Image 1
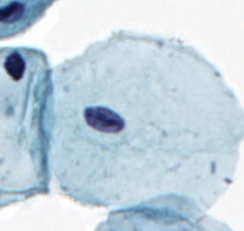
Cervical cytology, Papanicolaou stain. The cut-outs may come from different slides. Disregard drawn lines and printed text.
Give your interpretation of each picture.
Intermediate squamous cell(s). Category: normal cellular component.
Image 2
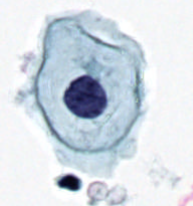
This shows intermediate squamous cell(s).
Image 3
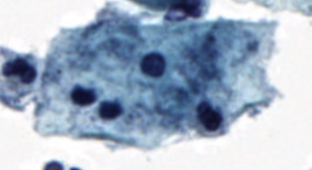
This shows Gardnerella vaginalis.
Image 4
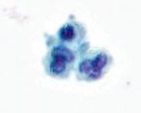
The finding here is polymorphonuclear neutrophil(s).
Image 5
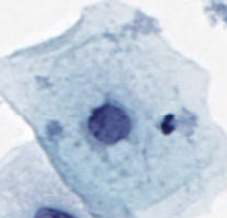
Seen here: intermediate squamous cell(s) (category: normal cellular component).
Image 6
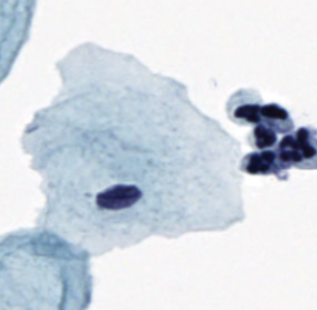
Seen here: intermediate squamous cell(s) (category: normal cellular component).